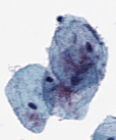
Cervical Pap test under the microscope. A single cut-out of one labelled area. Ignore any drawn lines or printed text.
Read as intermediate squamous cell(s).